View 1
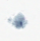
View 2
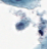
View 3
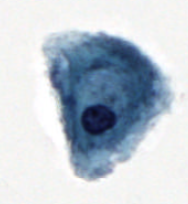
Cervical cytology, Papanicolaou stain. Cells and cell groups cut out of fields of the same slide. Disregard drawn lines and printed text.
View 1: Trichomonas vaginalis
View 2: Trichomonas vaginalis
View 3: intermediate squamous cell(s)